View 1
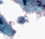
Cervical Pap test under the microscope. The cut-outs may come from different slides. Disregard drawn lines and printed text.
Finding: Trichomonas vaginalis
Category: organism
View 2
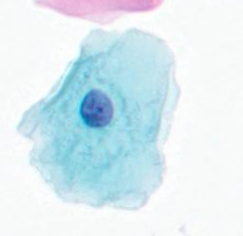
Finding: intermediate squamous cell(s)
Category: normal cellular component
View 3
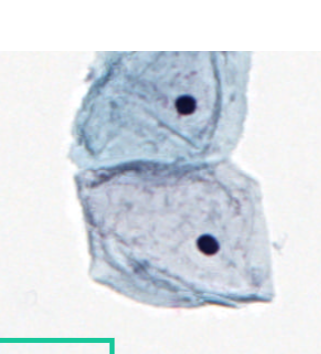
Finding: superficial squamous cell(s)
Category: normal cellular component
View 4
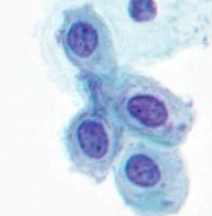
Finding: squamous metaplasia
Category: non-neoplastic finding
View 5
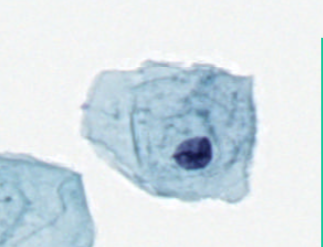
Finding: intermediate squamous cell(s)
Category: normal cellular component